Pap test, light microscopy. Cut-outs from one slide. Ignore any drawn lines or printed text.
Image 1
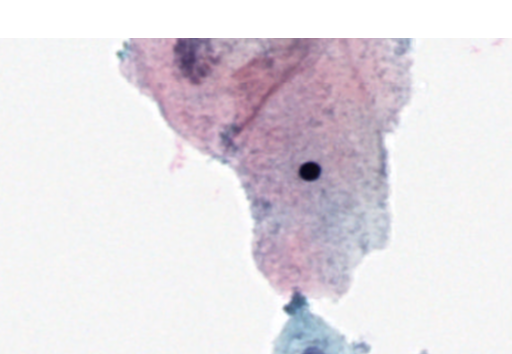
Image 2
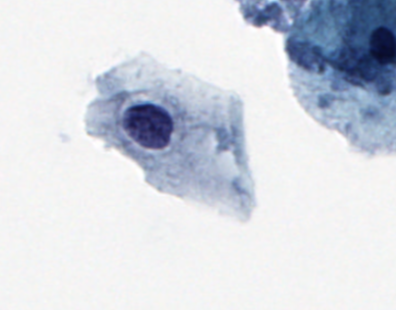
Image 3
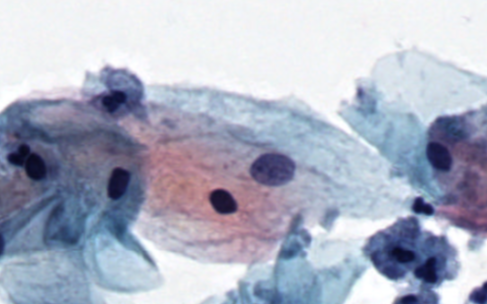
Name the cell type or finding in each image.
Image 1: Gardnerella vaginalis
Image 2: atypical squamous cells of undetermined significance (ASC-US)
Image 3: intermediate squamous cell(s)